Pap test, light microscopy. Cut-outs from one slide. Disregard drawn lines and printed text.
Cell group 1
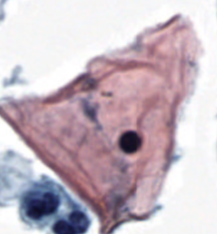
Finding: superficial squamous cell(s)
Category: normal cellular component
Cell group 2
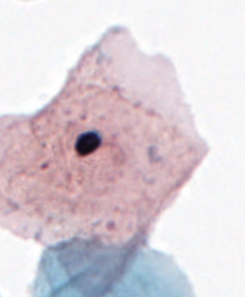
Finding: superficial squamous cell(s)
Category: normal cellular component